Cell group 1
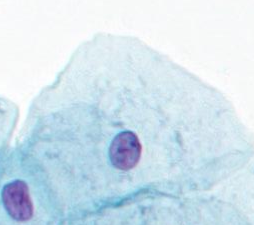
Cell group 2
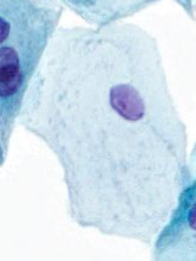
Papanicolaou-stained cervical cytology.
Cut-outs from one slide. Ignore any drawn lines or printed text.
Cell group 1: intermediate squamous cell(s)
Cell group 2: intermediate squamous cell(s)